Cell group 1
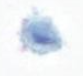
Gynecologic cytology (Pap test).
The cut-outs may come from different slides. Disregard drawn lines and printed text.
The finding here is Trichomonas vaginalis.
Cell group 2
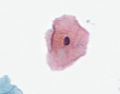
Seen here: superficial squamous cell(s) (category: normal cellular component).
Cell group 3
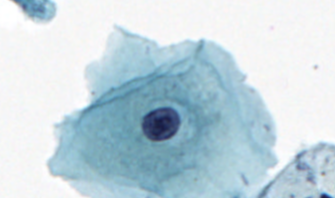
Intermediate squamous cell(s). Category: normal cellular component.
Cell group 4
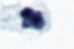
Read as neutrophil(s).
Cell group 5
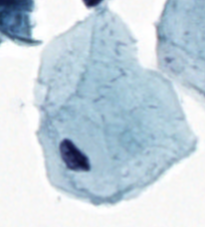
Superficial squamous cell(s). Category: normal cellular component.
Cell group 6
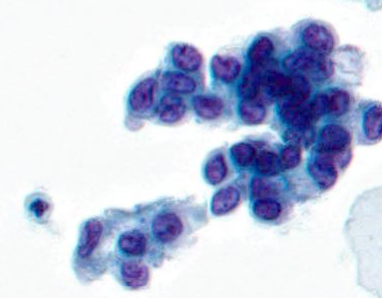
This shows endometrial cells.
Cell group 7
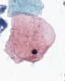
Interpretation: superficial squamous cell(s).
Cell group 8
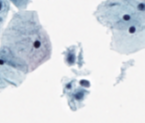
Trichomonas vaginalis.